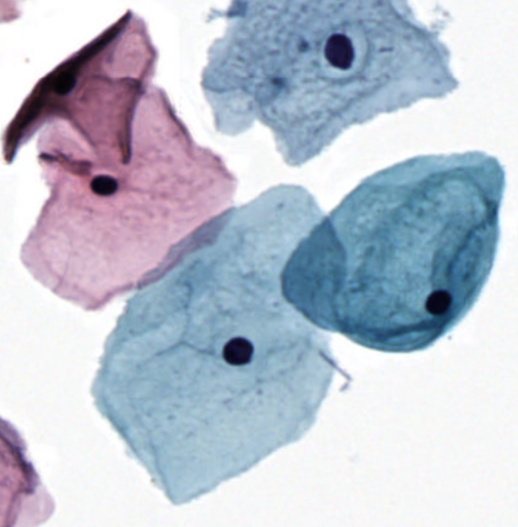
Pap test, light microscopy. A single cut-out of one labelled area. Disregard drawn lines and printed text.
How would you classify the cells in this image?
Read as superficial squamous cell(s).